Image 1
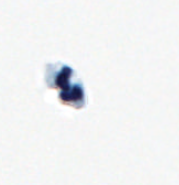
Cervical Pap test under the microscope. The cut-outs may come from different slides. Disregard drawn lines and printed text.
{"finding": "neutrophil(s)"}
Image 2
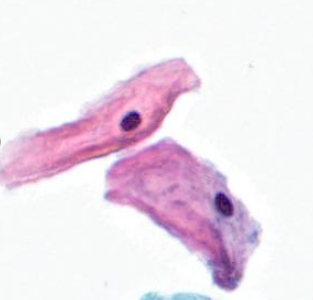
{"finding": "superficial squamous cell(s)", "category": "normal cellular component"}
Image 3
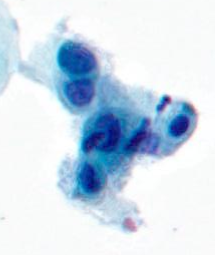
{"finding": "squamous metaplasia", "category": "non-neoplastic finding"}
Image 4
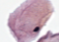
{"finding": "superficial squamous cell(s)", "category": "normal cellular component"}
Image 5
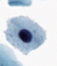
{"finding": "LSIL", "category": "epithelial cell abnormality, squamous"}